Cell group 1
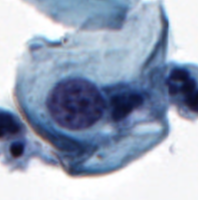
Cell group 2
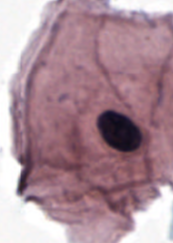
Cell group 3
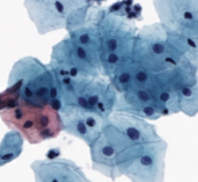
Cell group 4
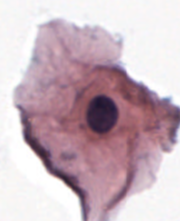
Cervical cytology, Papanicolaou stain.
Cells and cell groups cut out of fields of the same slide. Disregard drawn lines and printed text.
Cell group 1: atypical squamous cells of undetermined significance (ASC-US)
Cell group 2: superficial squamous cell(s)
Cell group 3: intermediate squamous cell(s)
Cell group 4: superficial squamous cell(s)